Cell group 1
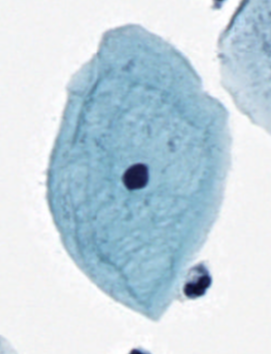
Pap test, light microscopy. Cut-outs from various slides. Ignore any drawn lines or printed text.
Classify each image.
Interpretation: superficial squamous cell(s).
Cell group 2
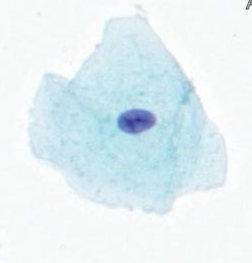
Seen here: intermediate squamous cell(s) (category: normal cellular component).
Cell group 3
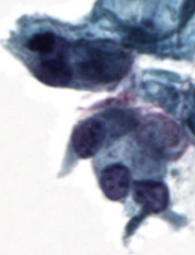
Endocervical cell(s). Category: normal cellular component.
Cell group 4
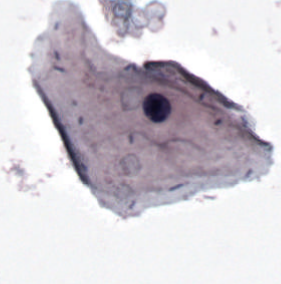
Superficial squamous cell(s). Category: normal cellular component.
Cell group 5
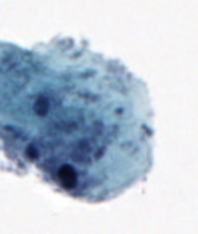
Seen here: superficial squamous cell(s) (category: normal cellular component).